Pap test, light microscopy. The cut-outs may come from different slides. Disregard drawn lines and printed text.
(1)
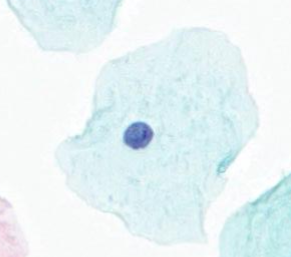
Read as intermediate squamous cell(s).
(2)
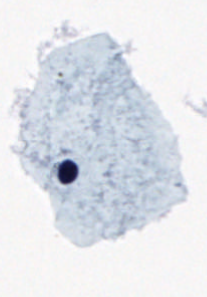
The finding here is superficial squamous cell(s).
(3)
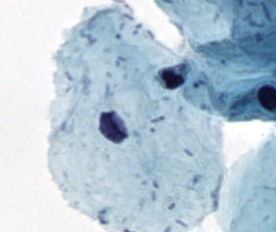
Superficial squamous cell(s). Category: normal cellular component.
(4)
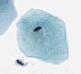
This shows intermediate squamous cell(s).
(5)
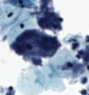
Seen here: Gardnerella vaginalis (category: organism).
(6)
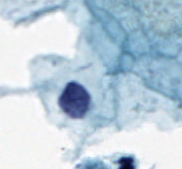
Seen here: intermediate squamous cell(s) (category: normal cellular component).
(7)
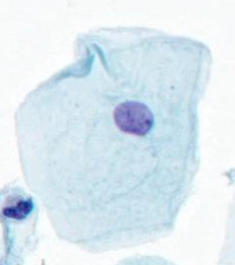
Read as intermediate squamous cell(s).
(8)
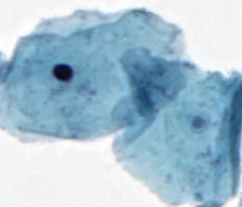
The finding here is superficial squamous cell(s).